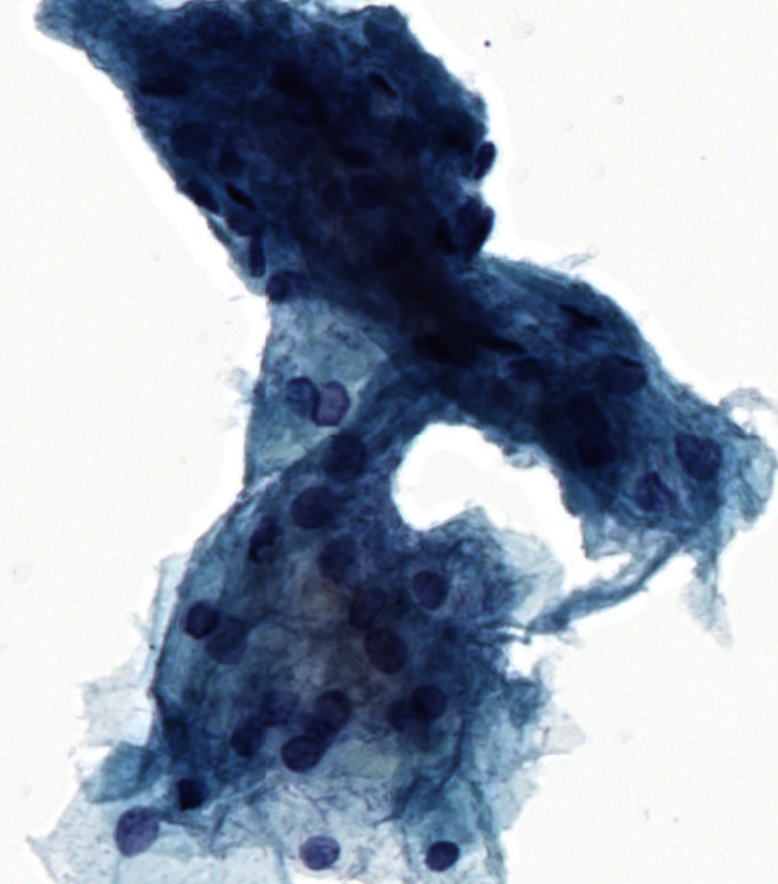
Pap test, light microscopy.
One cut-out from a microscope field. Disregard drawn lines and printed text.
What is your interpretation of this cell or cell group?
Gardnerella vaginalis (shift in flora suggestive of bacterial vaginosis). Category: organism.